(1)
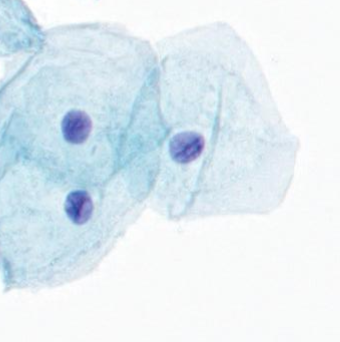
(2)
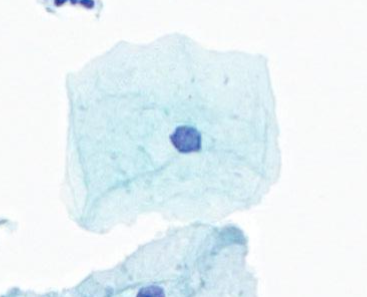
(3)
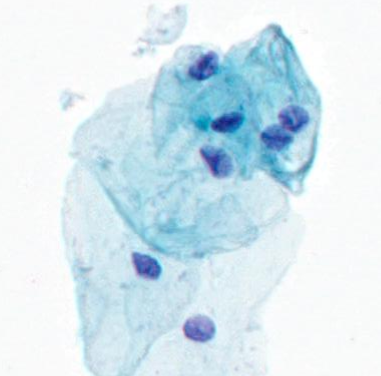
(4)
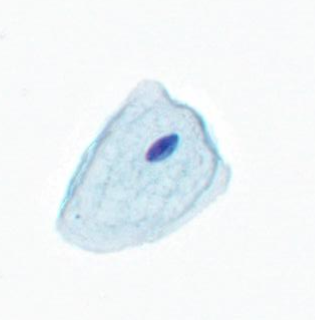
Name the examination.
Cervical cytology, Papanicolaou stain.
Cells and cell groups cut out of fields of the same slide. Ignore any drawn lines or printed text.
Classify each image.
Image 1: intermediate squamous cell(s)
Image 2: intermediate squamous cell(s)
Image 3: intermediate squamous cell(s)
Image 4: intermediate squamous cell(s)